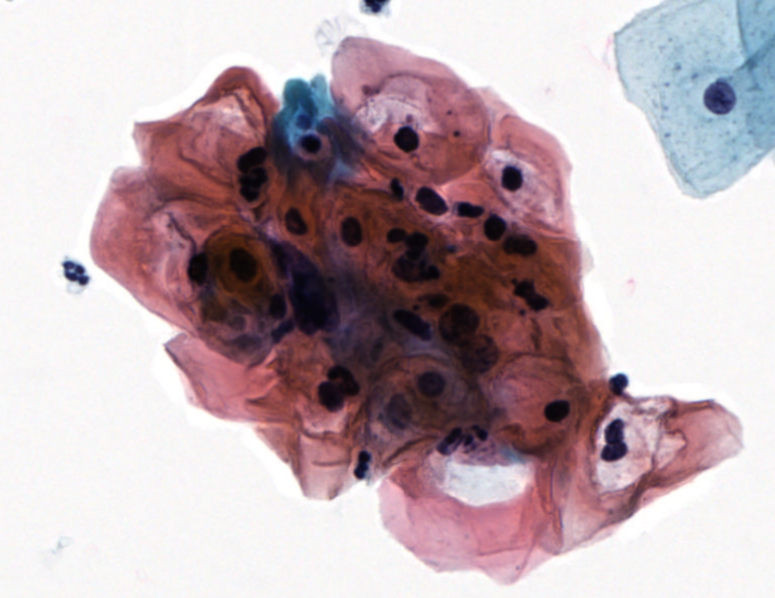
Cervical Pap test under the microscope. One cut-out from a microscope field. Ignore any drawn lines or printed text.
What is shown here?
Low-grade squamous intraepithelial lesion (LSIL). Category: epithelial cell abnormality, squamous.